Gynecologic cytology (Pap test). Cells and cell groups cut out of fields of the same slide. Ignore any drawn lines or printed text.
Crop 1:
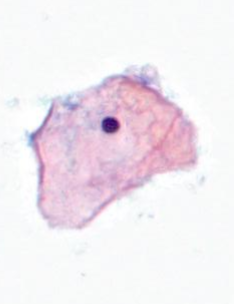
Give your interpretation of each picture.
Read as superficial squamous cell(s).
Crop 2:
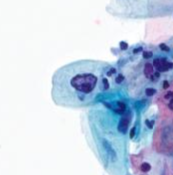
Low-grade squamous intraepithelial lesion (LSIL).
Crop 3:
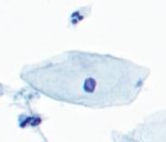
Seen here: intermediate squamous cell(s) (category: normal cellular component).
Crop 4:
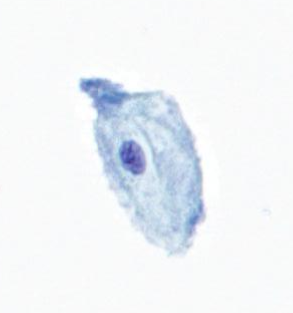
Interpretation: shift in flora suggestive of bacterial vaginosis.